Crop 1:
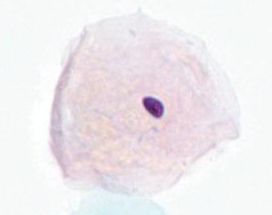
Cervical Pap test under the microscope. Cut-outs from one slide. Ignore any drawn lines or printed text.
{"finding": "superficial squamous cell(s)", "category": "normal cellular component"}
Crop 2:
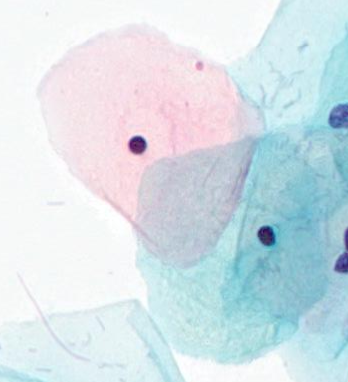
{"finding": "superficial squamous cell(s)", "category": "normal cellular component"}
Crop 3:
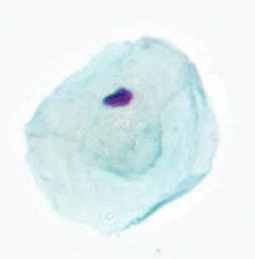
{"finding": "superficial squamous cell(s)", "category": "normal cellular component"}